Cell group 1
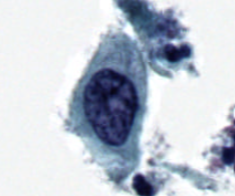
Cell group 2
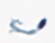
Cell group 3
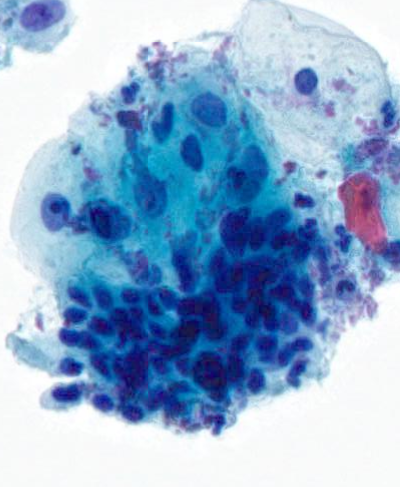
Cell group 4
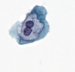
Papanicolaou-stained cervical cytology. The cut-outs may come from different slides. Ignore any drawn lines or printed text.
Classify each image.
Cell group 1: high-grade squamous intraepithelial lesion (HSIL)
Cell group 2: endocervical glandular cell(s)
Cell group 3: high-grade squamous intraepithelial lesion (HSIL)
Cell group 4: LSIL